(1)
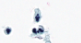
Cervical cytology, Papanicolaou stain.
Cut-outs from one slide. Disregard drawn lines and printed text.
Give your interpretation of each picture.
The finding here is neutrophil(s).
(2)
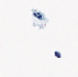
The finding here is neutrophil(s).
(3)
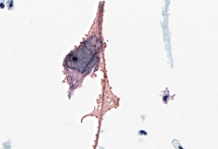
Read as keratotic change.
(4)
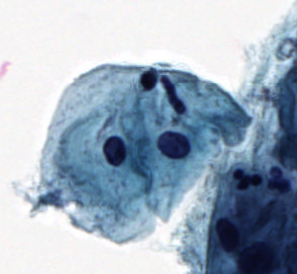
Intermediate squamous cell(s).